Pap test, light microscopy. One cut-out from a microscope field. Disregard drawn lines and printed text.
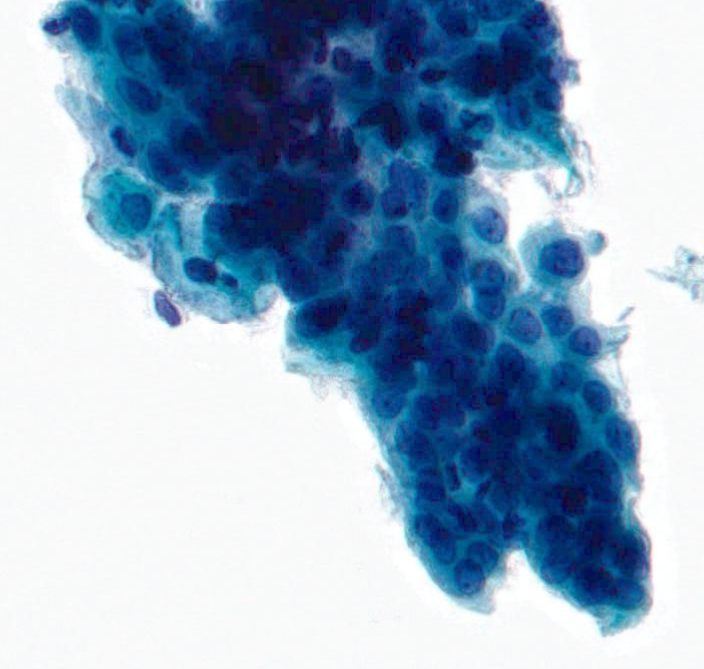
Read as endocervical cell(s).